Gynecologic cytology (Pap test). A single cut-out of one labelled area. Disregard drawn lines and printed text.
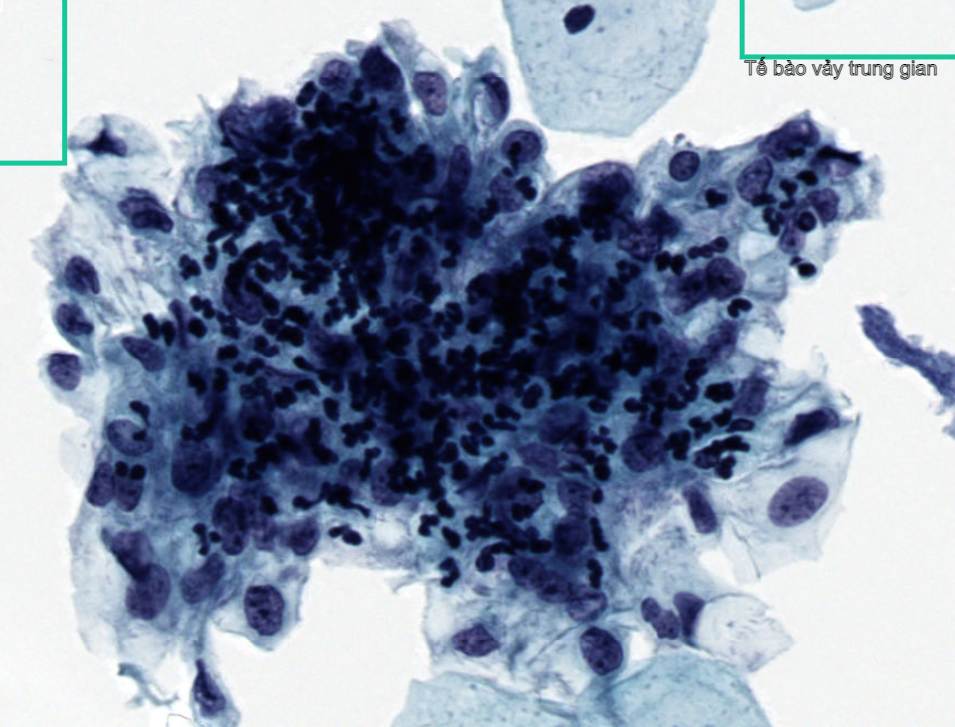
Finding: atypical squamous cells of undetermined significance (ASC-US)
Category: epithelial cell abnormality, squamous